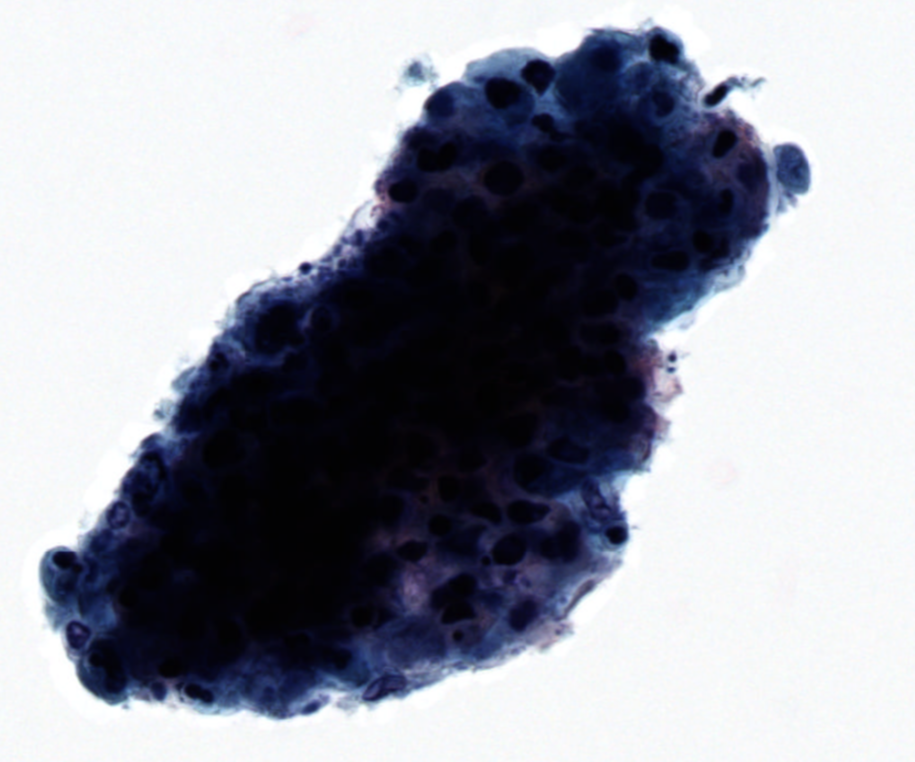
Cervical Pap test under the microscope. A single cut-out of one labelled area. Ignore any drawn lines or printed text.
Seen here: endocervical glandular cell(s) (category: normal cellular component).